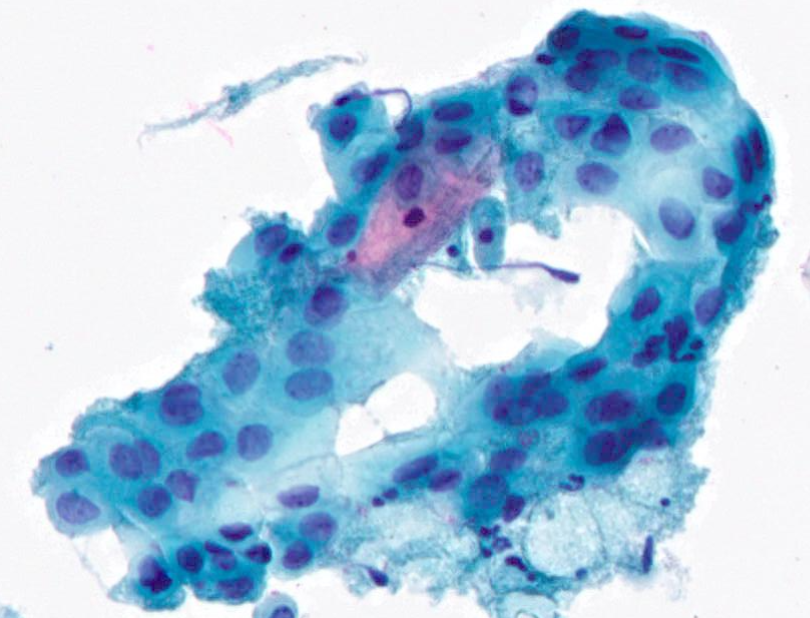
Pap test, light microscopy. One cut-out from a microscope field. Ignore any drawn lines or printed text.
{"finding": "parabasal cell(s)", "category": "normal cellular component"}